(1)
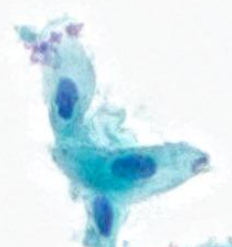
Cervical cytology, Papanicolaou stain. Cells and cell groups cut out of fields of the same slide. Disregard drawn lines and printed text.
Interpretation: squamous metaplasia.
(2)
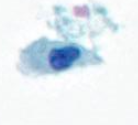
Read as squamous metaplasia.
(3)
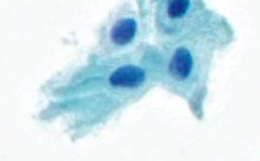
Seen here: squamous metaplasia (category: non-neoplastic finding).
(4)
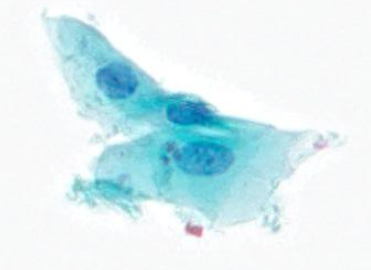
Squamous metaplasia. Category: non-neoplastic finding.
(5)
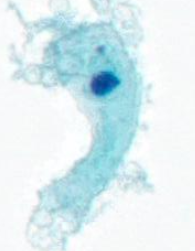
The finding here is squamous metaplasia.